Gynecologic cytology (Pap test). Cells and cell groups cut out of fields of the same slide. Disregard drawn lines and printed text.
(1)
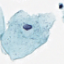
{"finding": "intermediate squamous cell(s)", "category": "normal cellular component"}
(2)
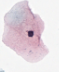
{"finding": "superficial squamous cell(s)", "category": "normal cellular component"}
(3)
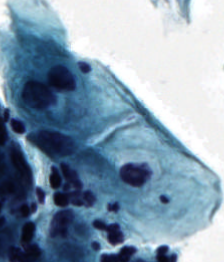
{"finding": "intermediate squamous cell(s)", "category": "normal cellular component"}
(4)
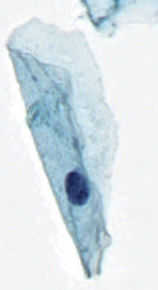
{"finding": "intermediate squamous cell(s)", "category": "normal cellular component"}
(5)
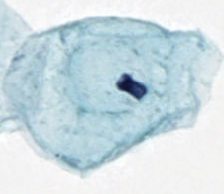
{"finding": "intermediate squamous cell(s)", "category": "normal cellular component"}